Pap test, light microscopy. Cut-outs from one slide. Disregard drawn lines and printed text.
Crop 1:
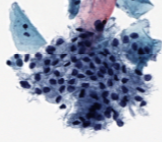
Finding: endocervical glandular cell(s)
Category: normal cellular component
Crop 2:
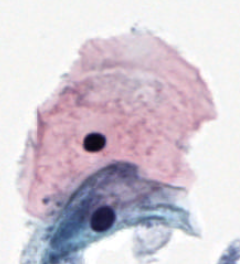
Finding: superficial squamous cell(s)
Category: normal cellular component
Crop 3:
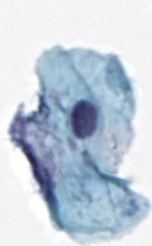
Finding: intermediate squamous cell(s)
Category: normal cellular component
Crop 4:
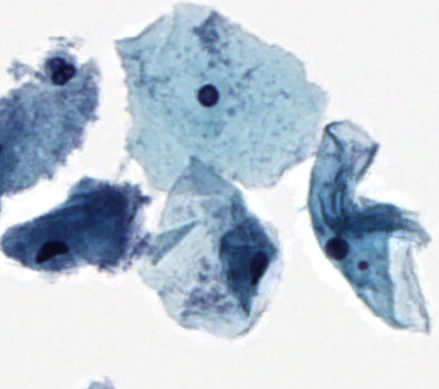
Finding: shift in flora suggestive of bacterial vaginosis
Category: organism
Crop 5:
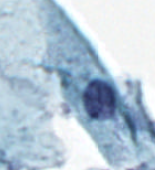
Finding: intermediate squamous cell(s)
Category: normal cellular component
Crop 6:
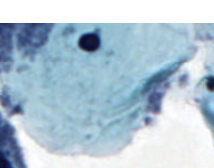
Finding: superficial squamous cell(s)
Category: normal cellular component